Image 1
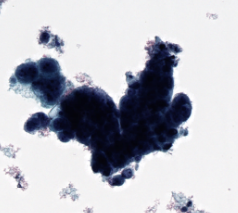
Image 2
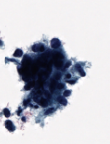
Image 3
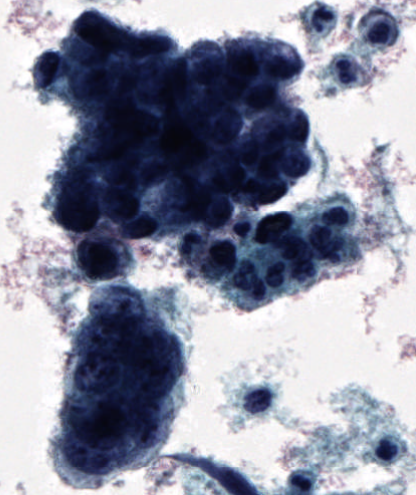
Gynecologic cytology (Pap test).
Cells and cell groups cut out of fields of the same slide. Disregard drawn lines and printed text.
Image 1: adenocarcinoma, not otherwise specified
Image 2: atypical glandular cells, favor neoplastic
Image 3: adenocarcinoma, not otherwise specified